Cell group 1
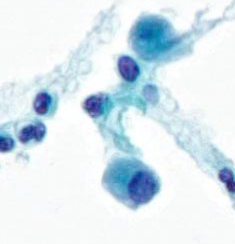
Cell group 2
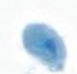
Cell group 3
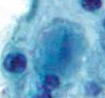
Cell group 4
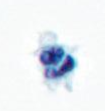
Papanicolaou-stained cervical cytology.
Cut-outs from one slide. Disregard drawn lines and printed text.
Cell group 1: endocervical cell(s)
Cell group 2: Trichomonas vaginalis
Cell group 3: Trichomonas vaginalis
Cell group 4: polymorphonuclear neutrophil(s)